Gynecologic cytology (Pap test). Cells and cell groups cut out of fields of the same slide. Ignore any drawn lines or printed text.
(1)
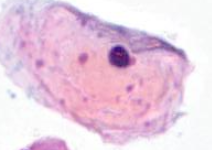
Superficial squamous cell(s).
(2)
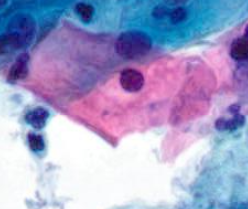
This shows superficial squamous cell(s).
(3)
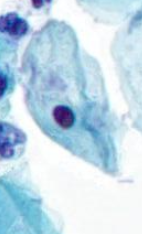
Superficial squamous cell(s). Category: normal cellular component.
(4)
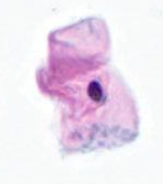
This shows superficial squamous cell(s).
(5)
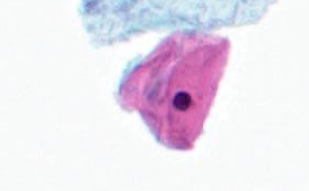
The finding here is superficial squamous cell(s).
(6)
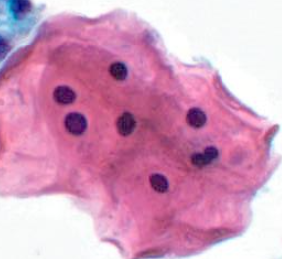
This shows superficial squamous cell(s).
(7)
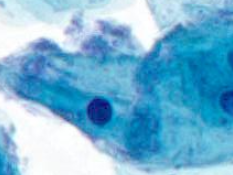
The finding here is Gardnerella vaginalis.
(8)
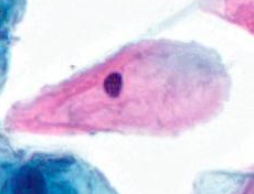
This shows superficial squamous cell(s).